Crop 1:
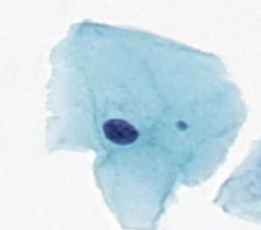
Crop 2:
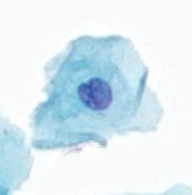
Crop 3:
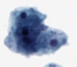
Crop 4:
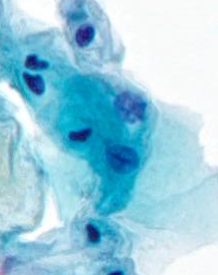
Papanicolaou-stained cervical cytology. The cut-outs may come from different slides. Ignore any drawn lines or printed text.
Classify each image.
Crop 1: intermediate squamous cell(s)
Crop 2: intermediate squamous cell(s)
Crop 3: Gardnerella vaginalis
Crop 4: low-grade squamous intraepithelial lesion (LSIL)